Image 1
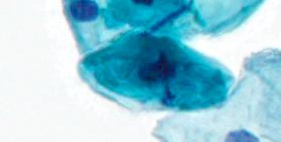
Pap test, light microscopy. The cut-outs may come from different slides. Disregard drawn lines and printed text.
Squamous metaplasia. Category: non-neoplastic finding.
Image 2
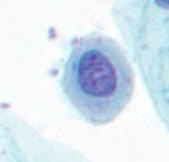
High-grade squamous intraepithelial lesion (HSIL).
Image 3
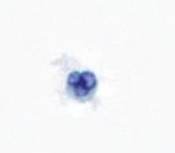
Interpretation: polymorphonuclear neutrophil(s).
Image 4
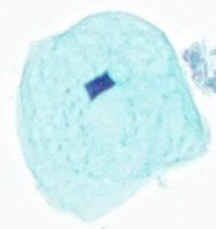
Superficial squamous cell(s).